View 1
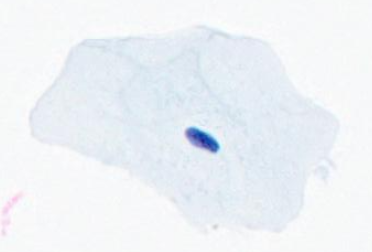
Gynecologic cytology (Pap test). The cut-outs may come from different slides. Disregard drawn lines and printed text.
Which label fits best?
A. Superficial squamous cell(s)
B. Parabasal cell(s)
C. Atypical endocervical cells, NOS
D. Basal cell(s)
A. Superficial squamous cell(s)
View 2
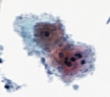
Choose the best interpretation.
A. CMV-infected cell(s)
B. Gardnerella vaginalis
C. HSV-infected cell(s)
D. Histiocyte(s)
B. Gardnerella vaginalis